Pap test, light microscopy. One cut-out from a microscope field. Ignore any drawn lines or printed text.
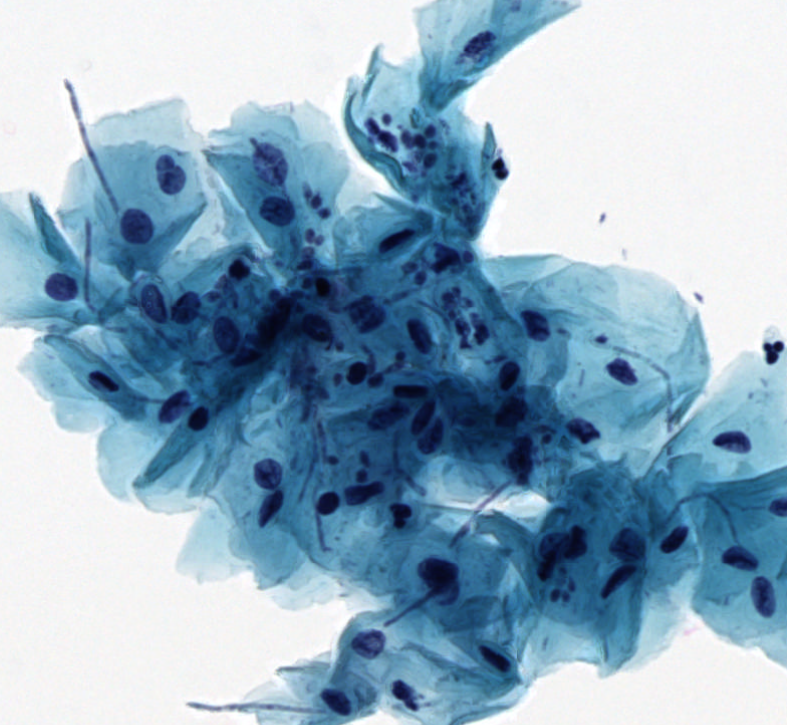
Candida spp. Category: organism.